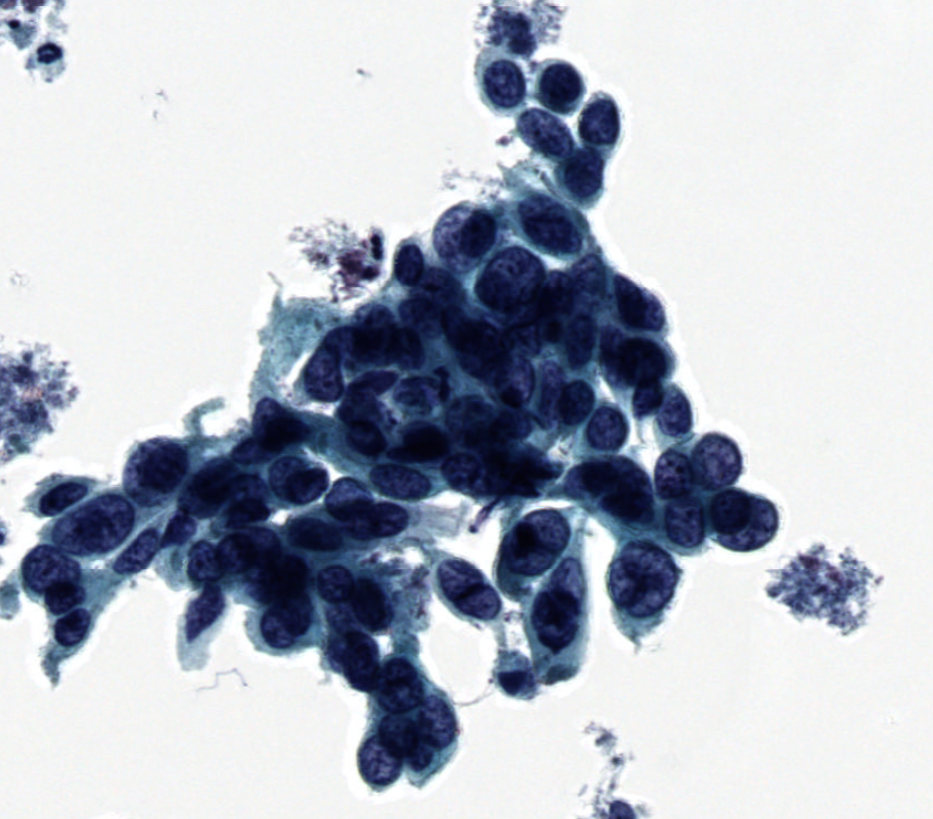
Papanicolaou-stained cervical cytology.
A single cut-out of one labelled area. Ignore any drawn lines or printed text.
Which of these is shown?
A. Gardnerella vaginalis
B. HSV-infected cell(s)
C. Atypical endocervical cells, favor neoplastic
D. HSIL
D. HSIL